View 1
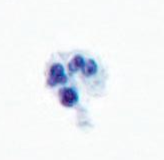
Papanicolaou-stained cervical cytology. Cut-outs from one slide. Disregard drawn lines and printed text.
The finding here is polymorphonuclear neutrophil(s).
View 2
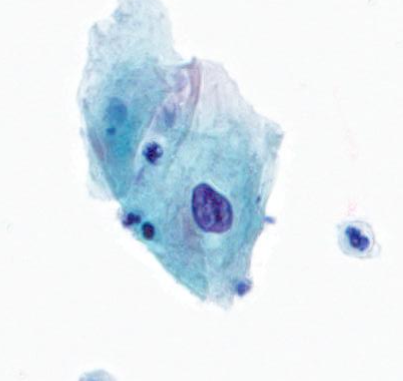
Intermediate squamous cell(s).
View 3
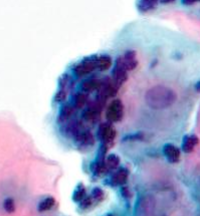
The finding here is polymorphonuclear neutrophil(s).
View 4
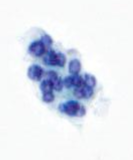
Polymorphonuclear neutrophil(s).
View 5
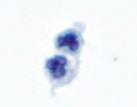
The finding here is polymorphonuclear neutrophil(s).